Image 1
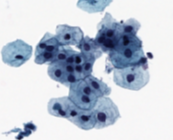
Cervical Pap test under the microscope.
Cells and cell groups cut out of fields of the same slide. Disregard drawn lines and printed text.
{"finding": "intermediate squamous cell(s)", "category": "normal cellular component"}
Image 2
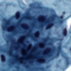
{"finding": "pregnancy-associated change", "category": "non-neoplastic finding"}
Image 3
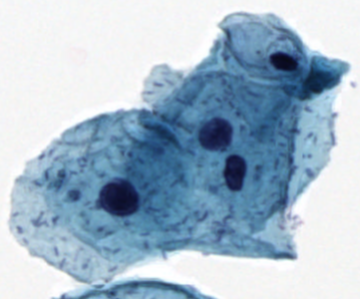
{"finding": "intermediate squamous cell(s)", "category": "normal cellular component"}
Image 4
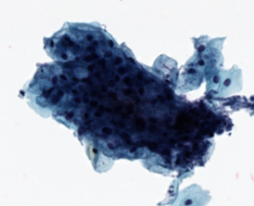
{"finding": "intermediate squamous cell(s)", "category": "normal cellular component"}
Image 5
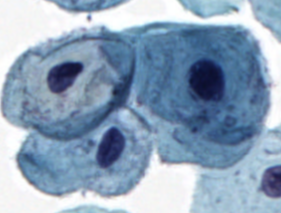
{"finding": "parabasal cell(s)", "category": "normal cellular component"}
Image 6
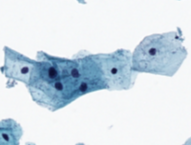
{"finding": "intermediate squamous cell(s)", "category": "normal cellular component"}